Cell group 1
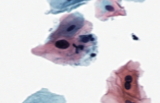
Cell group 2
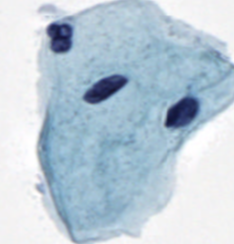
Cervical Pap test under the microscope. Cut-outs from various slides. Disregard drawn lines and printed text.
{"cell_group_1": "ASC-US", "cell_group_2": "superficial squamous cell(s)"}